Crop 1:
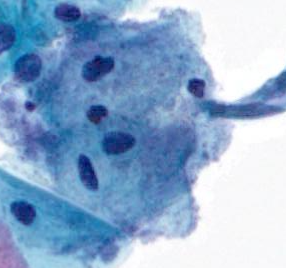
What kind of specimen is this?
Pap test, light microscopy.
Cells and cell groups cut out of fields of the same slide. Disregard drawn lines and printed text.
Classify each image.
Gardnerella vaginalis (shift in flora suggestive of bacterial vaginosis).
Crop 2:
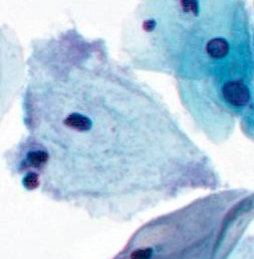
Gardnerella vaginalis (shift in flora suggestive of bacterial vaginosis).
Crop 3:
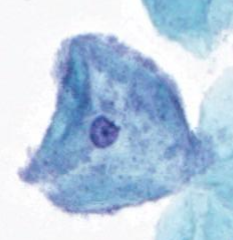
The finding here is Gardnerella vaginalis (shift in flora suggestive of bacterial vaginosis).
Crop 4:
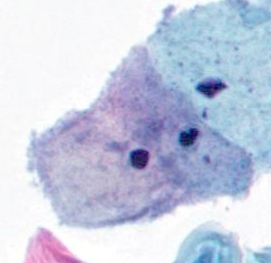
This shows Gardnerella vaginalis (shift in flora suggestive of bacterial vaginosis).
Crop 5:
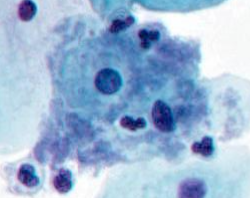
Interpretation: Gardnerella vaginalis (shift in flora suggestive of bacterial vaginosis).
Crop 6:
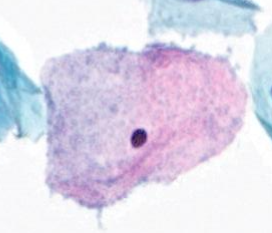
Gardnerella vaginalis (shift in flora suggestive of bacterial vaginosis). Category: organism.